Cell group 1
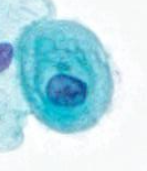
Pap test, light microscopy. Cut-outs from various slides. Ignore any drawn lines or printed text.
Finding: squamous metaplasia
Category: non-neoplastic finding
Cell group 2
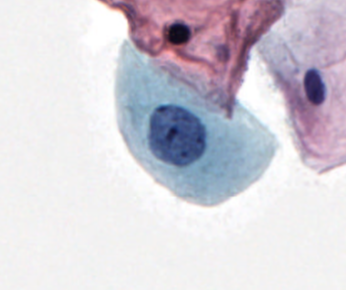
Finding: squamous metaplasia
Category: non-neoplastic finding
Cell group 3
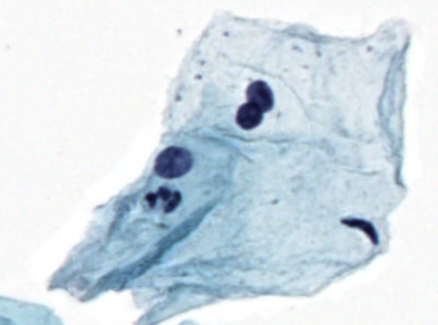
Finding: intermediate squamous cell(s)
Category: normal cellular component
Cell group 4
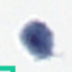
Finding: Trichomonas vaginalis
Category: organism
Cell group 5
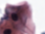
Finding: keratotic change
Category: non-neoplastic finding
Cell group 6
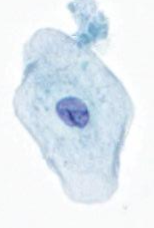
Finding: intermediate squamous cell(s)
Category: normal cellular component